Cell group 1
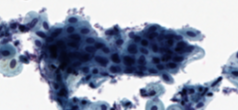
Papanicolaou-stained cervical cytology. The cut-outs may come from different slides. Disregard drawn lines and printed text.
The finding here is high-grade squamous intraepithelial lesion (HSIL).
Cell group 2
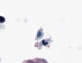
This shows Trichomonas vaginalis.
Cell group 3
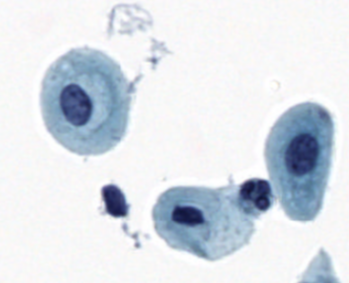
Parabasal cell(s). Category: normal cellular component.
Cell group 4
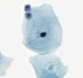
Superficial squamous cell(s). Category: normal cellular component.
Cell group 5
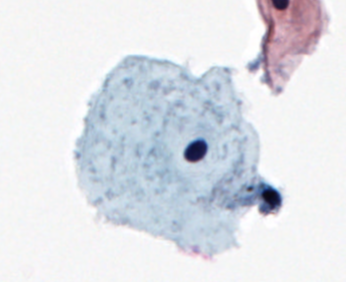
Interpretation: superficial squamous cell(s).
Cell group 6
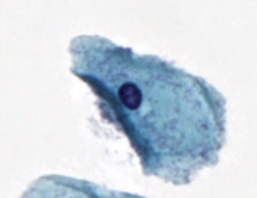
Interpretation: intermediate squamous cell(s).
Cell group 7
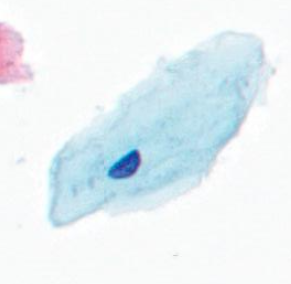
Intermediate squamous cell(s). Category: normal cellular component.
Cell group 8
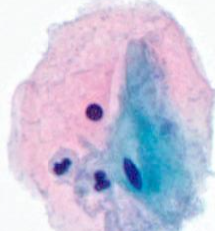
The finding here is superficial squamous cell(s).